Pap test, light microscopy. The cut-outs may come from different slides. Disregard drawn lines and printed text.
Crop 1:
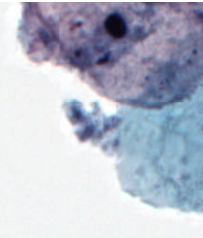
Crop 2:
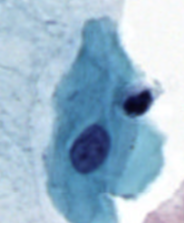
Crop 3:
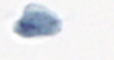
Crop 1: Gardnerella vaginalis (shift in flora suggestive of bacterial vaginosis)
Crop 2: intermediate squamous cell(s)
Crop 3: Trichomonas vaginalis